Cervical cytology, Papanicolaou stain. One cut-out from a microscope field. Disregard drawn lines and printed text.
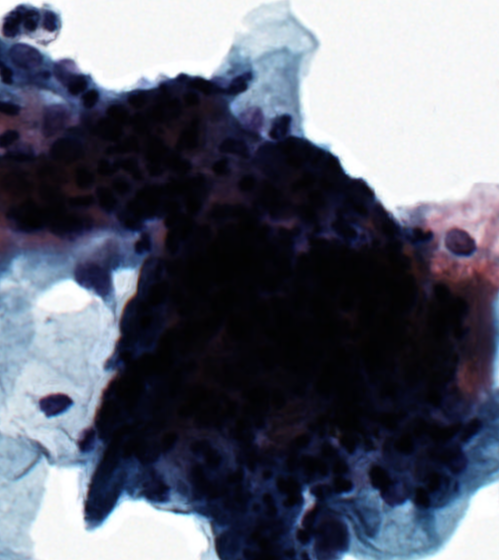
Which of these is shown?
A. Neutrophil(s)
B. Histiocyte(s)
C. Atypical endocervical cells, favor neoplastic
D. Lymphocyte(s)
A. Neutrophil(s)